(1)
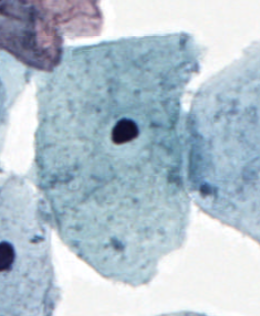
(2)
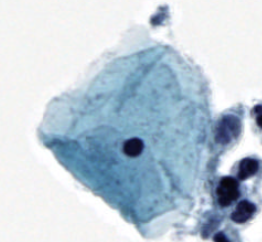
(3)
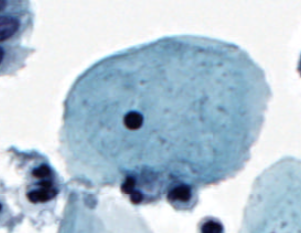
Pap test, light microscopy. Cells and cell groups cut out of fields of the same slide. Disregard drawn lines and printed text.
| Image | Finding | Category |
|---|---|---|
| 1 | superficial squamous cell(s) | normal cellular component |
| 2 | superficial squamous cell(s) | normal cellular component |
| 3 | superficial squamous cell(s) | normal cellular component |